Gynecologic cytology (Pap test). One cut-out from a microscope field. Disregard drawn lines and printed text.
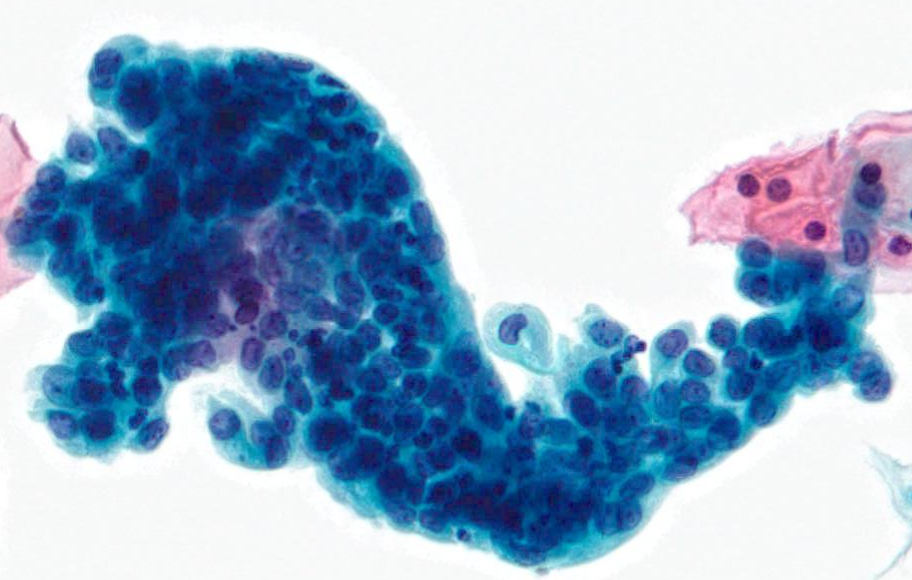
{"finding": "endocervical cell(s)", "category": "normal cellular component"}